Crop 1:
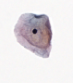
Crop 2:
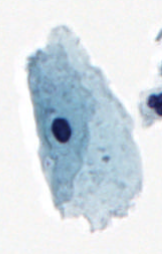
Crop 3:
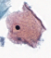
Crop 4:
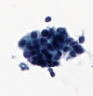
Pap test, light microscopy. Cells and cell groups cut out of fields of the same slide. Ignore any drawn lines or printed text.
Crop 1: superficial squamous cell(s)
Crop 2: intermediate squamous cell(s)
Crop 3: superficial squamous cell(s)
Crop 4: high-grade squamous intraepithelial lesion (HSIL)